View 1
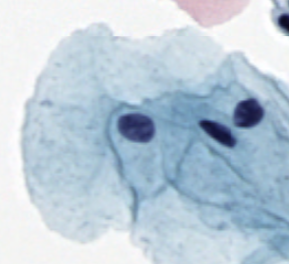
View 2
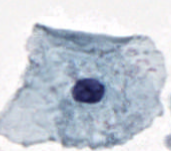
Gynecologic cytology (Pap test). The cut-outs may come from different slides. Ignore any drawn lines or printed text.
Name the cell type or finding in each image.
View 1: intermediate squamous cell(s)
View 2: intermediate squamous cell(s)